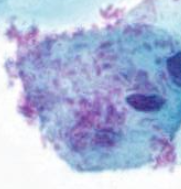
Papanicolaou-stained cervical cytology.
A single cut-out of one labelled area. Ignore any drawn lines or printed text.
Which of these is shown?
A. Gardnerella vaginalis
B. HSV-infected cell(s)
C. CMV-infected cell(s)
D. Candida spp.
A. Gardnerella vaginalis